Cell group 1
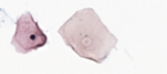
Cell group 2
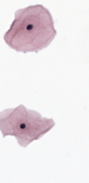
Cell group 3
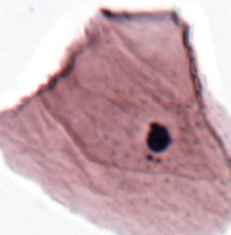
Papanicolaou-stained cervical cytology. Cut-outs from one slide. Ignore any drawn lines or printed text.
Cell group 1: superficial squamous cell(s)
Cell group 2: superficial squamous cell(s)
Cell group 3: superficial squamous cell(s)